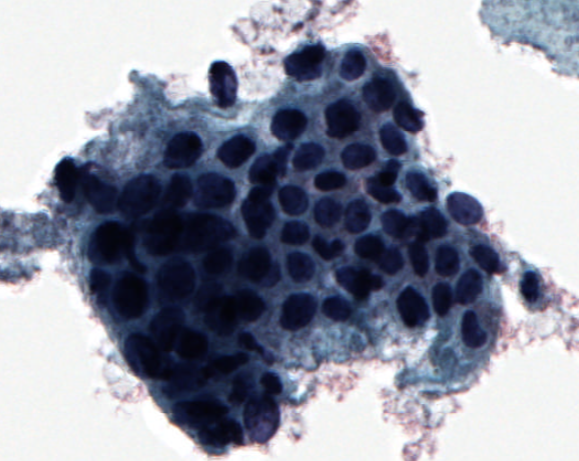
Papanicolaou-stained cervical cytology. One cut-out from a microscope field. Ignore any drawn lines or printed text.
Interpretation: high-grade squamous intraepithelial lesion (HSIL).